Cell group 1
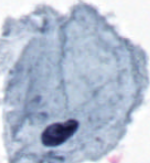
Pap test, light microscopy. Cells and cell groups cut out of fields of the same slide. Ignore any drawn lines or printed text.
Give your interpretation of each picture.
Interpretation: intermediate squamous cell(s).
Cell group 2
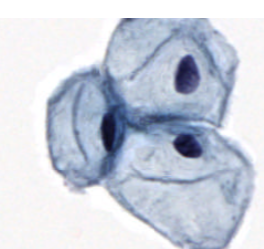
Superficial squamous cell(s).
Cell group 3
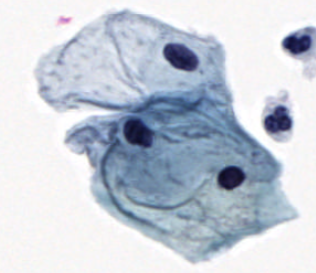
Superficial squamous cell(s).
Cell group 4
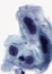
Read as low-grade squamous intraepithelial lesion (LSIL).
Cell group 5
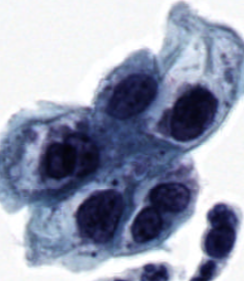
Seen here: low-grade squamous intraepithelial lesion (LSIL) (category: epithelial cell abnormality, squamous).